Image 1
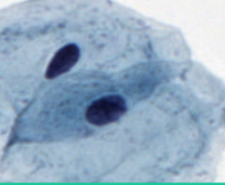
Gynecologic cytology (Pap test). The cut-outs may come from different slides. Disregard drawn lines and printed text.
{"finding": "intermediate squamous cell(s)", "category": "normal cellular component"}
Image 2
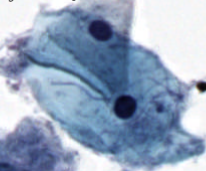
{"finding": "intermediate squamous cell(s)", "category": "normal cellular component"}
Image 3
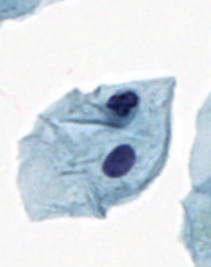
{"finding": "intermediate squamous cell(s)", "category": "normal cellular component"}